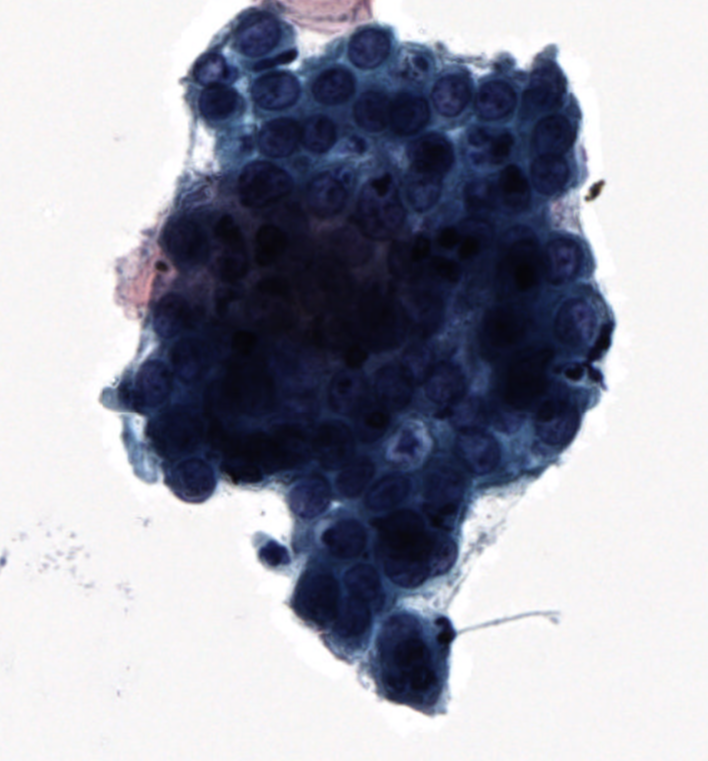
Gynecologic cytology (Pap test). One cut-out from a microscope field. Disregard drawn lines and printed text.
Finding: endometrial cells